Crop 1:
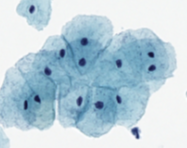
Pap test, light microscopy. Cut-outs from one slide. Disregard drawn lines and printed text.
Finding: intermediate squamous cell(s)
Category: normal cellular component
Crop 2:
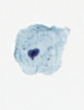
Finding: intermediate squamous cell(s)
Category: normal cellular component
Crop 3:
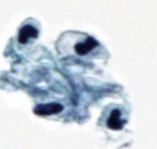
Finding: polymorphonuclear neutrophil(s)
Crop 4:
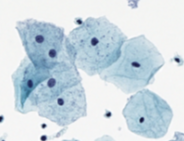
Finding: intermediate squamous cell(s)
Category: normal cellular component
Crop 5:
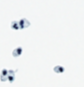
Finding: polymorphonuclear neutrophil(s)